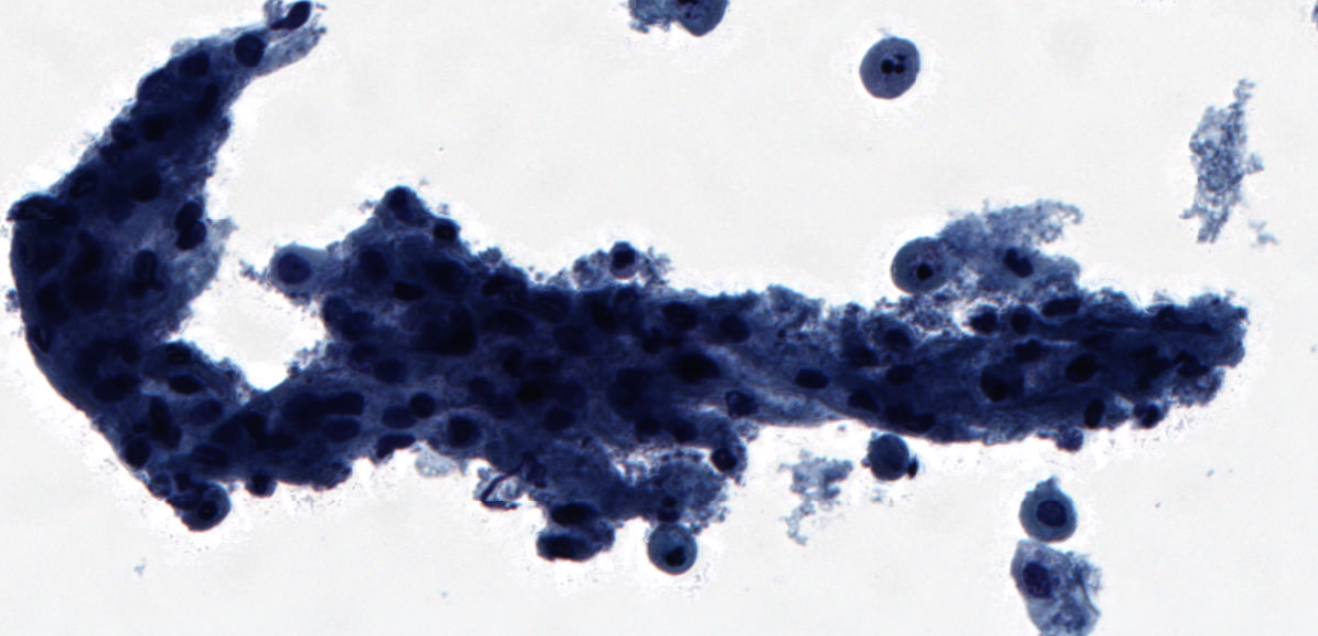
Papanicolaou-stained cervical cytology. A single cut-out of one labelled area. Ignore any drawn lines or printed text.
Parabasal cell(s). Category: normal cellular component.